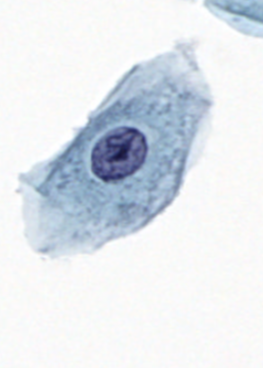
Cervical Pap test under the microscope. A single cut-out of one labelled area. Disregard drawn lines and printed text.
Finding: atypical squamous cells of undetermined significance (ASC-US)
Category: epithelial cell abnormality, squamous